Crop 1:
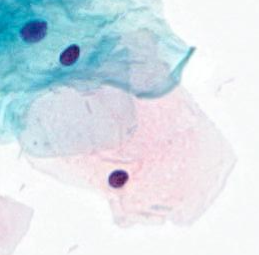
Gynecologic cytology (Pap test).
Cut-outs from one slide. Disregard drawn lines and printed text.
Finding: superficial squamous cell(s)
Category: normal cellular component
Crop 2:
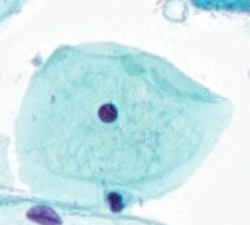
Finding: superficial squamous cell(s)
Category: normal cellular component
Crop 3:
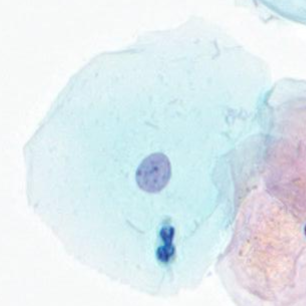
Finding: intermediate squamous cell(s)
Category: normal cellular component